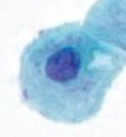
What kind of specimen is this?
Gynecologic cytology (Pap test).
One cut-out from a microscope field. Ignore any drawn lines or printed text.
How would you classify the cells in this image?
Seen here: squamous metaplasia (category: non-neoplastic finding).